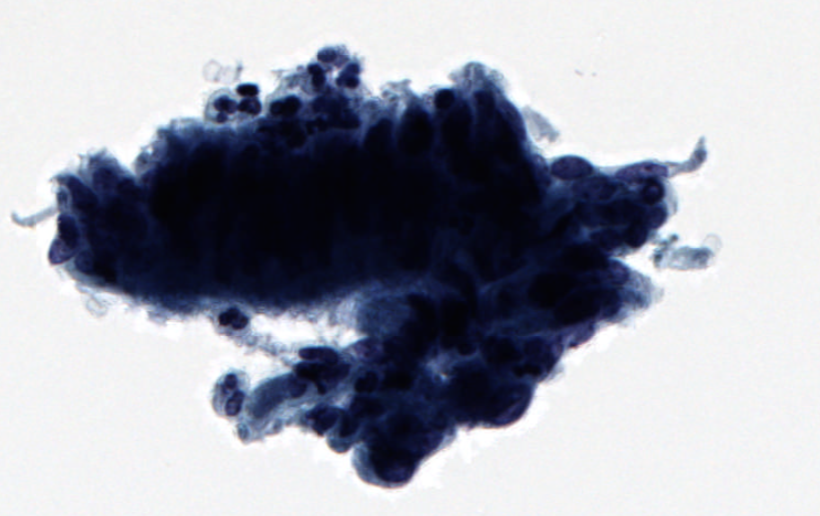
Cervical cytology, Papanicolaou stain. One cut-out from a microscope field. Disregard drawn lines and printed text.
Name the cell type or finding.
Endocervical cell(s). Category: normal cellular component.